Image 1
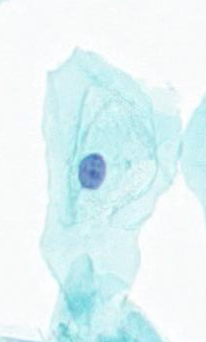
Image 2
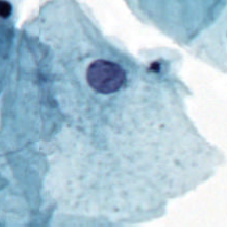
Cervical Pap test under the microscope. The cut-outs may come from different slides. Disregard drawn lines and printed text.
Image 1: intermediate squamous cell(s)
Image 2: intermediate squamous cell(s)